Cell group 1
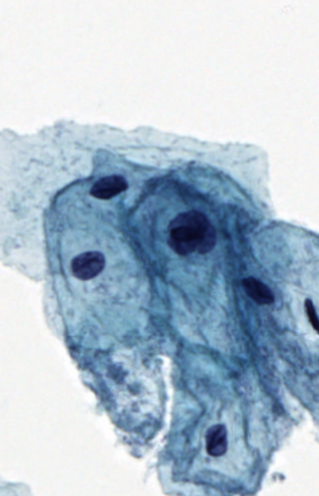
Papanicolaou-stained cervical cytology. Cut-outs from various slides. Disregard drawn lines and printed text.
This shows intermediate squamous cell(s).
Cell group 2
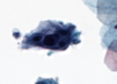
The finding here is low-grade squamous intraepithelial lesion (LSIL).
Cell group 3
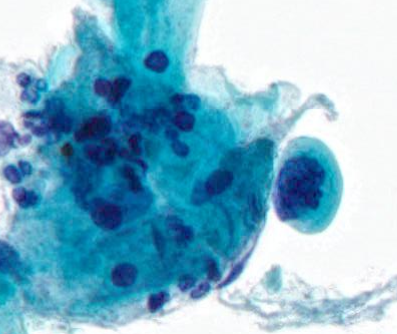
The finding here is atypical squamous cells, cannot exclude HSIL (ASC-H).
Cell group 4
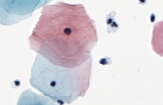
Interpretation: superficial squamous cell(s).
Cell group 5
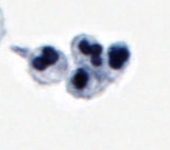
Read as polymorphonuclear neutrophil(s).